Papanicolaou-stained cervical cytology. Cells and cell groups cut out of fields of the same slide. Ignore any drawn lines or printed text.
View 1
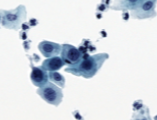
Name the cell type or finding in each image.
This shows squamous metaplasia.
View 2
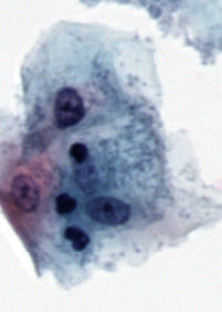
This shows Gardnerella vaginalis (shift in flora suggestive of bacterial vaginosis).
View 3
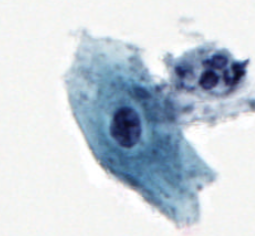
Read as intermediate squamous cell(s).